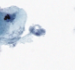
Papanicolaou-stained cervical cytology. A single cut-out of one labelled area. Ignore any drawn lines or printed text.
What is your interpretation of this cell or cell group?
This shows Trichomonas vaginalis.